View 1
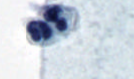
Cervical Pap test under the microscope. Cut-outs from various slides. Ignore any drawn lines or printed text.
{"finding": "neutrophil(s)"}
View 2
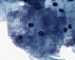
{"finding": "Gardnerella vaginalis", "category": "organism"}
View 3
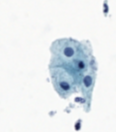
{"finding": "intermediate squamous cell(s)", "category": "normal cellular component"}
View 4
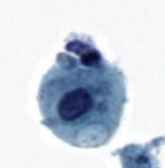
{"finding": "squamous metaplasia", "category": "non-neoplastic finding"}